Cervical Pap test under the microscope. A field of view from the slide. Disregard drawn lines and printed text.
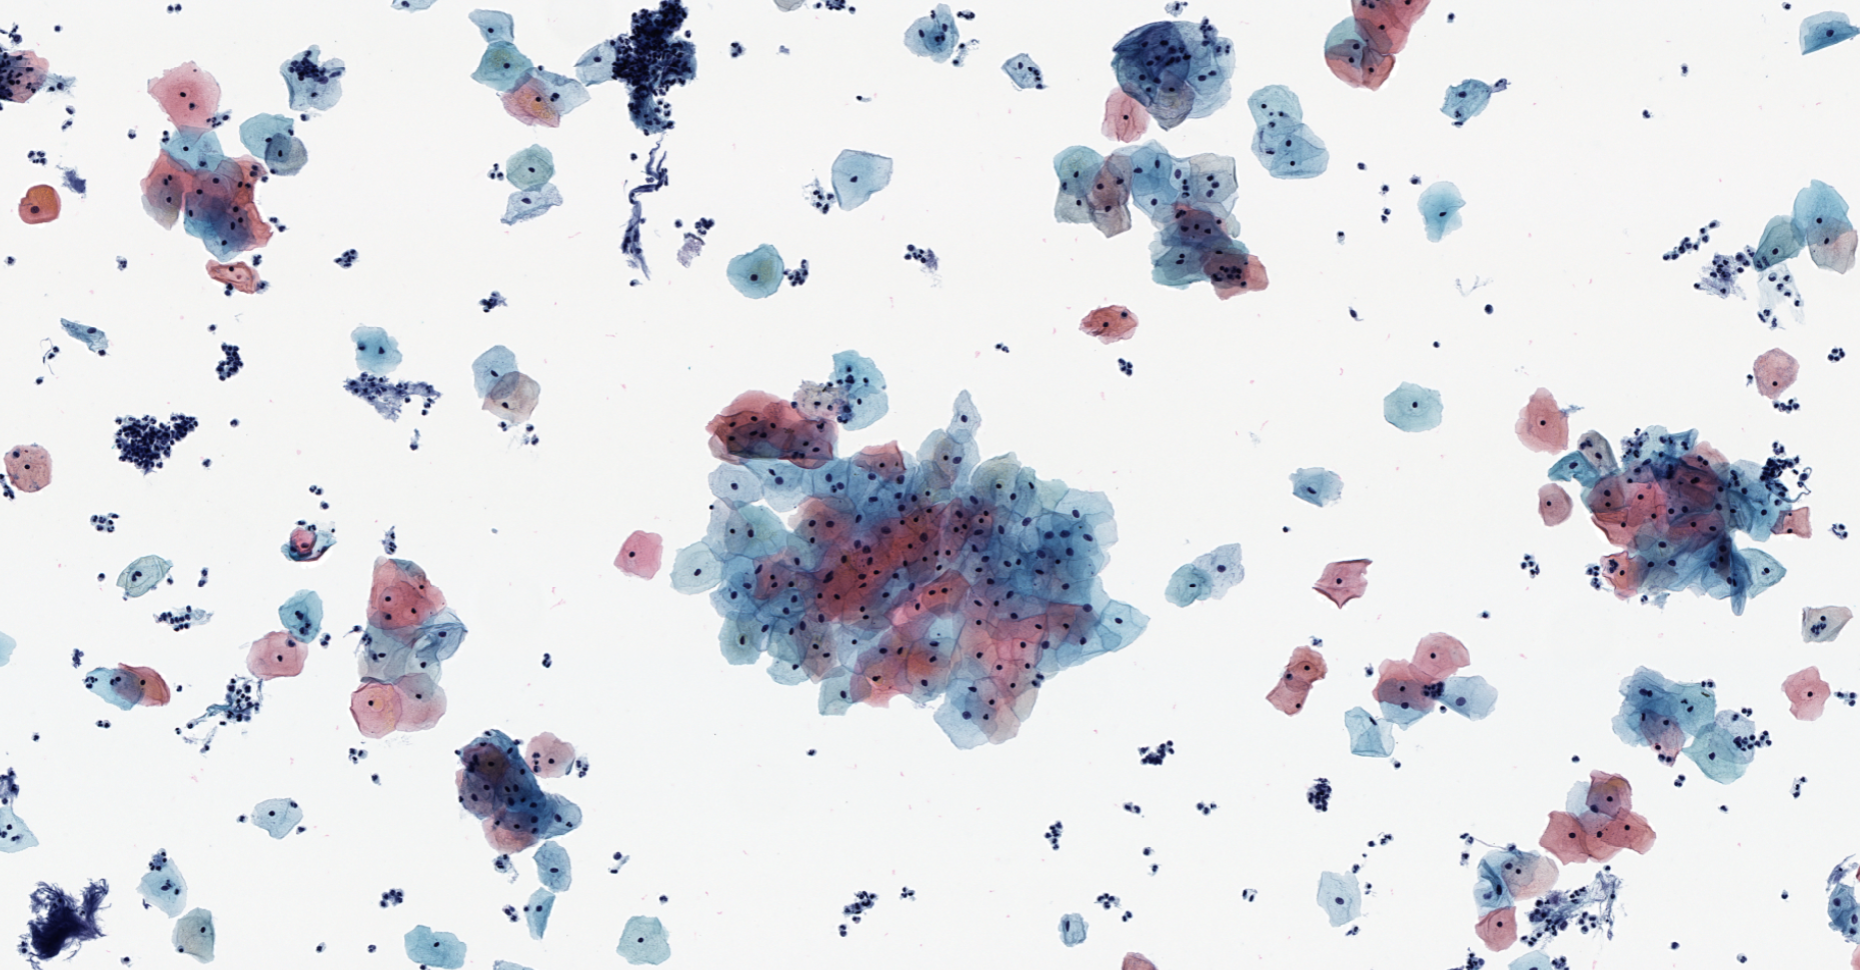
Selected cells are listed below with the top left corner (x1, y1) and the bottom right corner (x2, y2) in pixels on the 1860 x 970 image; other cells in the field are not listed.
1. Intermediate squamous cell(s): x1=645, y1=405, x2=1180, y2=772